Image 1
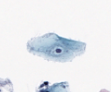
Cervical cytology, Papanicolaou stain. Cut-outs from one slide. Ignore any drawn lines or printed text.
Interpretation: squamous cell(s) with a perinuclear halo.
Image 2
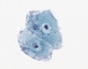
Squamous cell(s) with a perinuclear halo.
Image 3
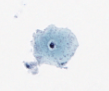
This shows squamous cell(s) with a perinuclear halo.
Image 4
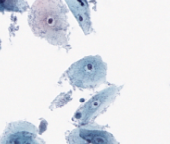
The finding here is squamous cell(s) with a perinuclear halo.
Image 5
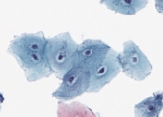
This shows squamous cell(s) with a perinuclear halo.
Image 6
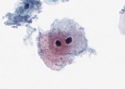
Interpretation: squamous cell(s) with a perinuclear halo.
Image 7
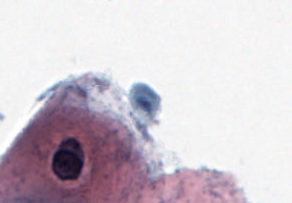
Read as Trichomonas vaginalis.
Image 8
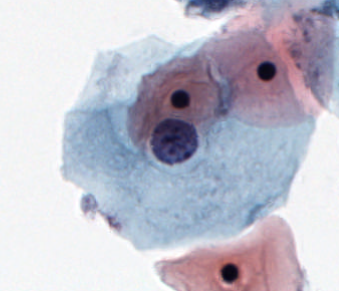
The finding here is ASC-US.